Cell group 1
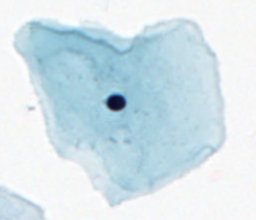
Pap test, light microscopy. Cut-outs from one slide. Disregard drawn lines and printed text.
Finding: superficial squamous cell(s)
Category: normal cellular component
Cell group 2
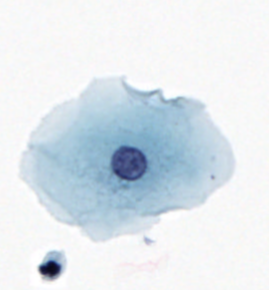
Finding: intermediate squamous cell(s)
Category: normal cellular component
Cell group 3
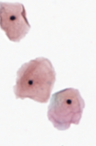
Finding: superficial squamous cell(s)
Category: normal cellular component
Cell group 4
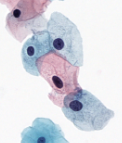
Finding: ASC-US
Category: epithelial cell abnormality, squamous
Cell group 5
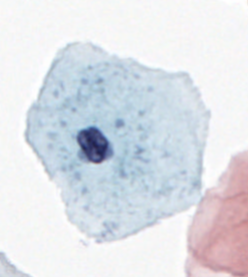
Finding: intermediate squamous cell(s)
Category: normal cellular component
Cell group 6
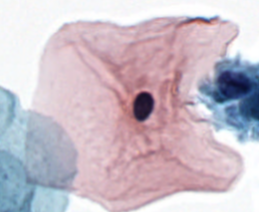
Finding: superficial squamous cell(s)
Category: normal cellular component